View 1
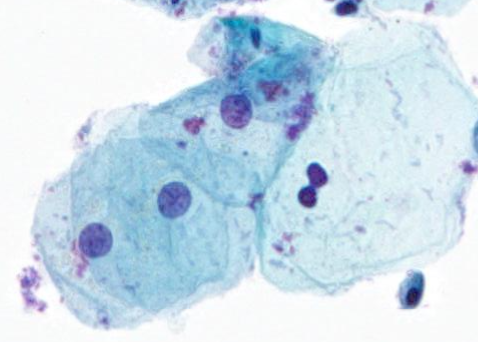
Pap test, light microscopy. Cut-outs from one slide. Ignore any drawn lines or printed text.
This shows intermediate squamous cell(s).
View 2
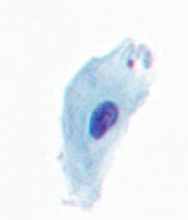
Intermediate squamous cell(s). Category: normal cellular component.
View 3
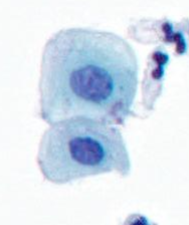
Interpretation: parabasal cell(s).
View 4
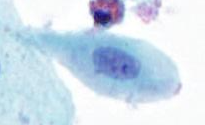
Interpretation: parabasal cell(s).
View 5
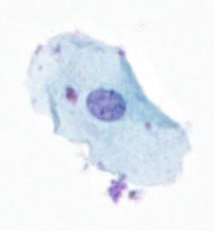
The finding here is intermediate squamous cell(s).
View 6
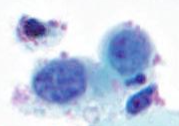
Interpretation: high-grade squamous intraepithelial lesion (HSIL).
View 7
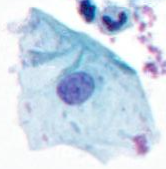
Intermediate squamous cell(s). Category: normal cellular component.
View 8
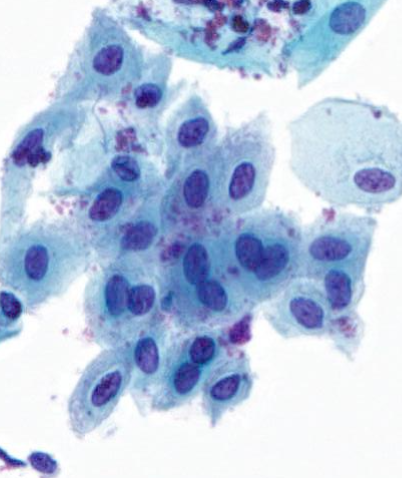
The finding here is parabasal cell(s).